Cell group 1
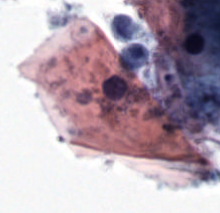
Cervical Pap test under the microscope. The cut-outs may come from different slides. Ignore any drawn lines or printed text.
Interpretation: superficial squamous cell(s).
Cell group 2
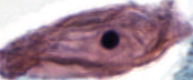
Superficial squamous cell(s).
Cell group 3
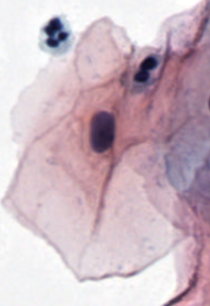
The finding here is intermediate squamous cell(s).
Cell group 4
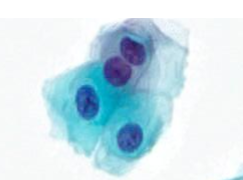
This shows parabasal cell(s).
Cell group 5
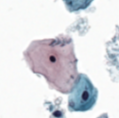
This shows superficial squamous cell(s).